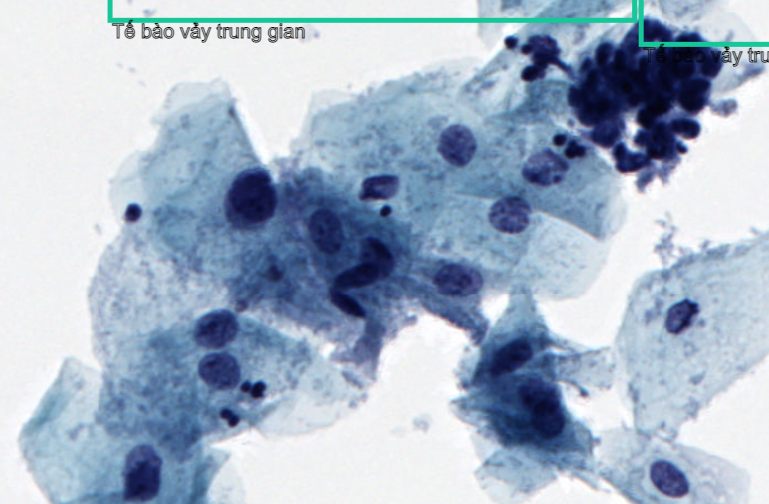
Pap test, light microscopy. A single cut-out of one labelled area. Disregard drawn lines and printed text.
Finding: Candida spp.
Category: organism